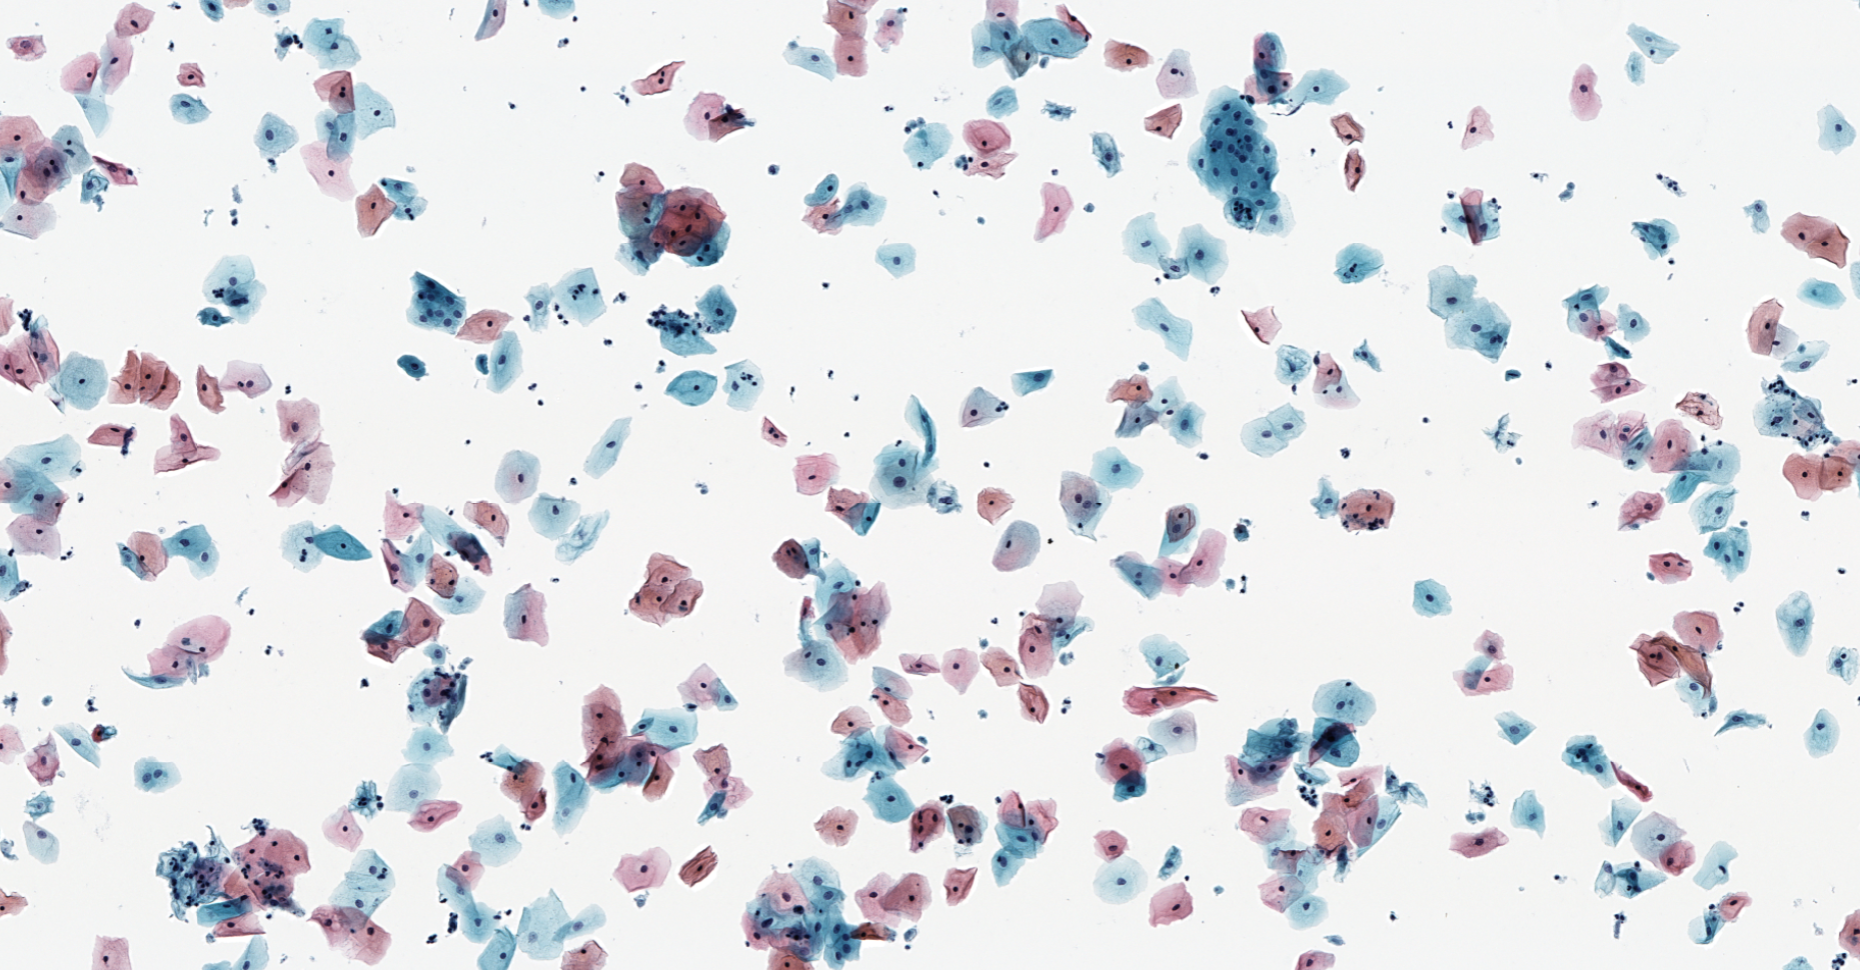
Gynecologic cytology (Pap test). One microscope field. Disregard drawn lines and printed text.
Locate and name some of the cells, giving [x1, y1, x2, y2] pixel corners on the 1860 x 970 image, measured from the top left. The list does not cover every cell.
- [839, 421, 961, 561]: intermediate squamous cell(s)